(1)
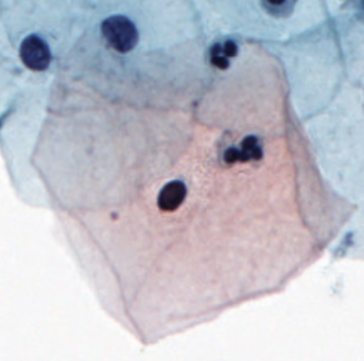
Gynecologic cytology (Pap test).
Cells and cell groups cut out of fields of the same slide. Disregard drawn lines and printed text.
{"finding": "superficial squamous cell(s)", "category": "normal cellular component"}
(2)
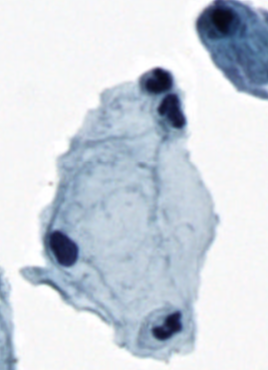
{"finding": "superficial squamous cell(s)", "category": "normal cellular component"}
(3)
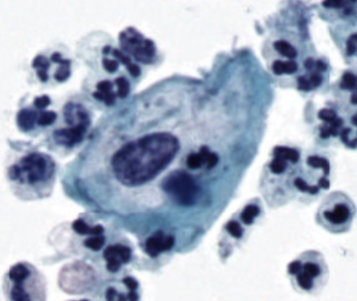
{"finding": "LSIL", "category": "epithelial cell abnormality, squamous"}
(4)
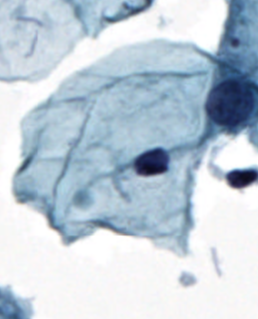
{"finding": "superficial squamous cell(s)", "category": "normal cellular component"}
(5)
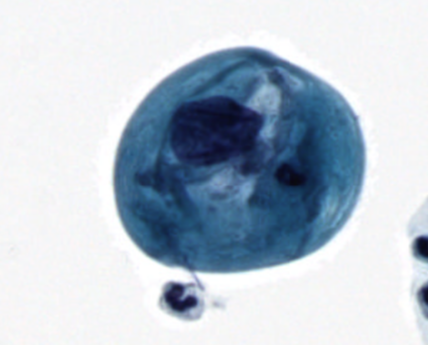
{"finding": "parabasal cell(s)", "category": "normal cellular component"}